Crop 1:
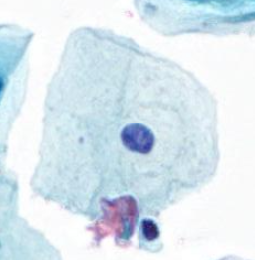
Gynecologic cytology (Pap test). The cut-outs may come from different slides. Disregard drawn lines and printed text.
Intermediate squamous cell(s). Category: normal cellular component.
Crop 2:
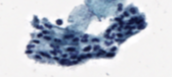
The finding here is endocervical cell(s).